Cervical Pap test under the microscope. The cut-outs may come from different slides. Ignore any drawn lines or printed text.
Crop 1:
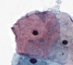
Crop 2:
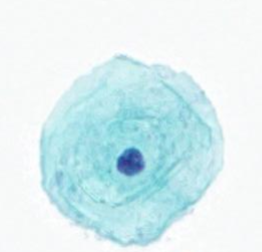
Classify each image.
Crop 1: superficial squamous cell(s)
Crop 2: intermediate squamous cell(s)